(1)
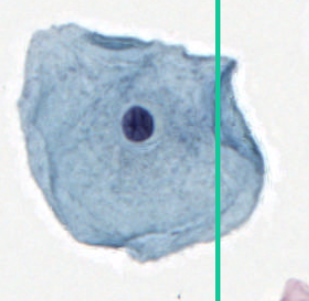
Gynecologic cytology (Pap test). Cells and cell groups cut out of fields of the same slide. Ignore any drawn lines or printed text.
Seen here: intermediate squamous cell(s) (category: normal cellular component).
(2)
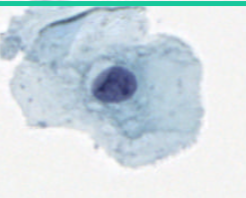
Intermediate squamous cell(s).
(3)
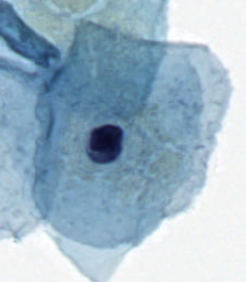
Seen here: intermediate squamous cell(s) (category: normal cellular component).
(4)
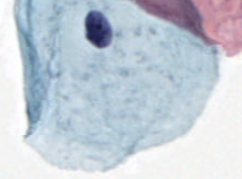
This shows intermediate squamous cell(s).
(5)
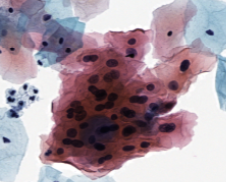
Read as ASC-US.